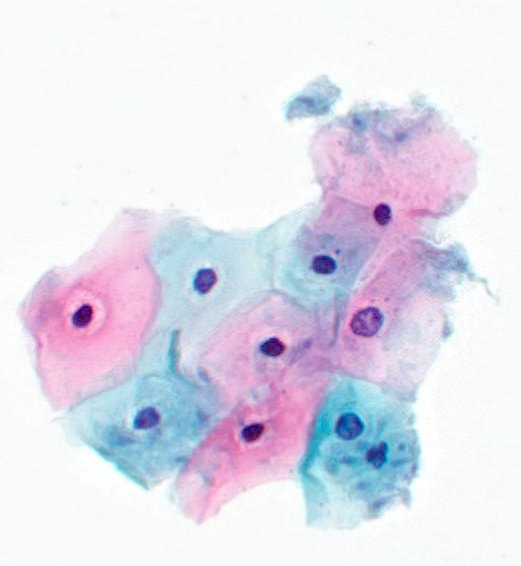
Gynecologic cytology (Pap test).
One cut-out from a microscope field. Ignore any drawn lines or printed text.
{"finding": "Trichomonas vaginalis", "category": "organism"}